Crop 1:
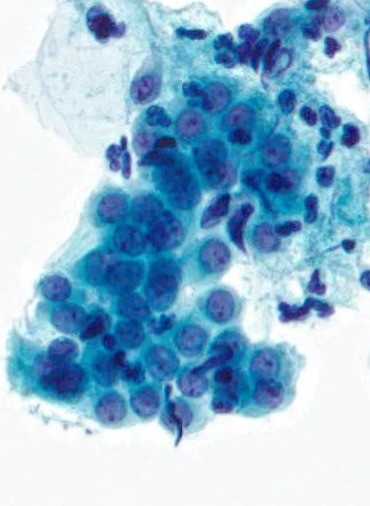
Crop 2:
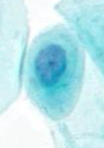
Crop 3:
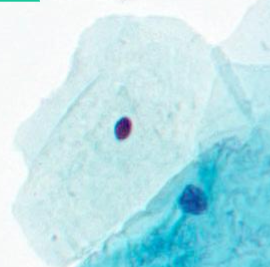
Cervical cytology, Papanicolaou stain.
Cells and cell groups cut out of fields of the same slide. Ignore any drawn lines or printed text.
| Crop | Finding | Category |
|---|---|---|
| 1 | endocervical glandular cell(s) | normal cellular component |
| 2 | squamous metaplasia | non-neoplastic finding |
| 3 | superficial squamous cell(s) | normal cellular component |